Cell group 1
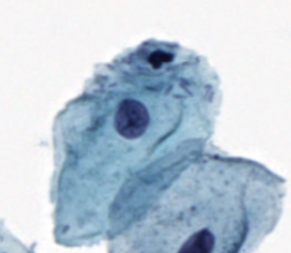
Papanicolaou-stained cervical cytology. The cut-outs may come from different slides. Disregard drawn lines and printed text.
Finding: intermediate squamous cell(s)
Category: normal cellular component
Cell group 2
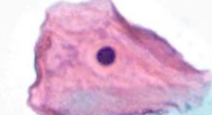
Finding: superficial squamous cell(s)
Category: normal cellular component
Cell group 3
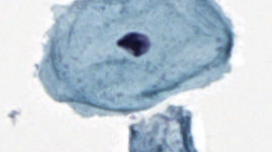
Finding: intermediate squamous cell(s)
Category: normal cellular component
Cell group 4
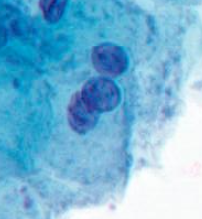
Finding: Gardnerella vaginalis (shift in flora suggestive of bacterial vaginosis)
Category: organism
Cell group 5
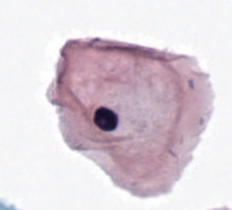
Finding: superficial squamous cell(s)
Category: normal cellular component